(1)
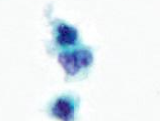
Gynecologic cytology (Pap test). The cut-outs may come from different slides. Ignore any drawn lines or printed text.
Finding: neutrophil(s)
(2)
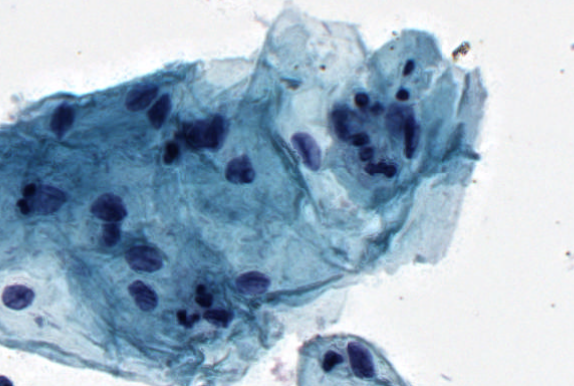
Finding: intermediate squamous cell(s)
Category: normal cellular component
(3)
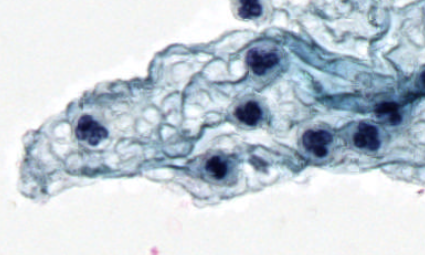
Finding: neutrophil(s)
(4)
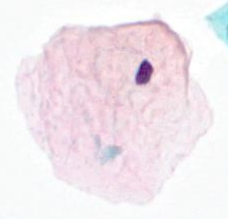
Finding: superficial squamous cell(s)
Category: normal cellular component
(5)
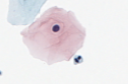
Finding: superficial squamous cell(s)
Category: normal cellular component